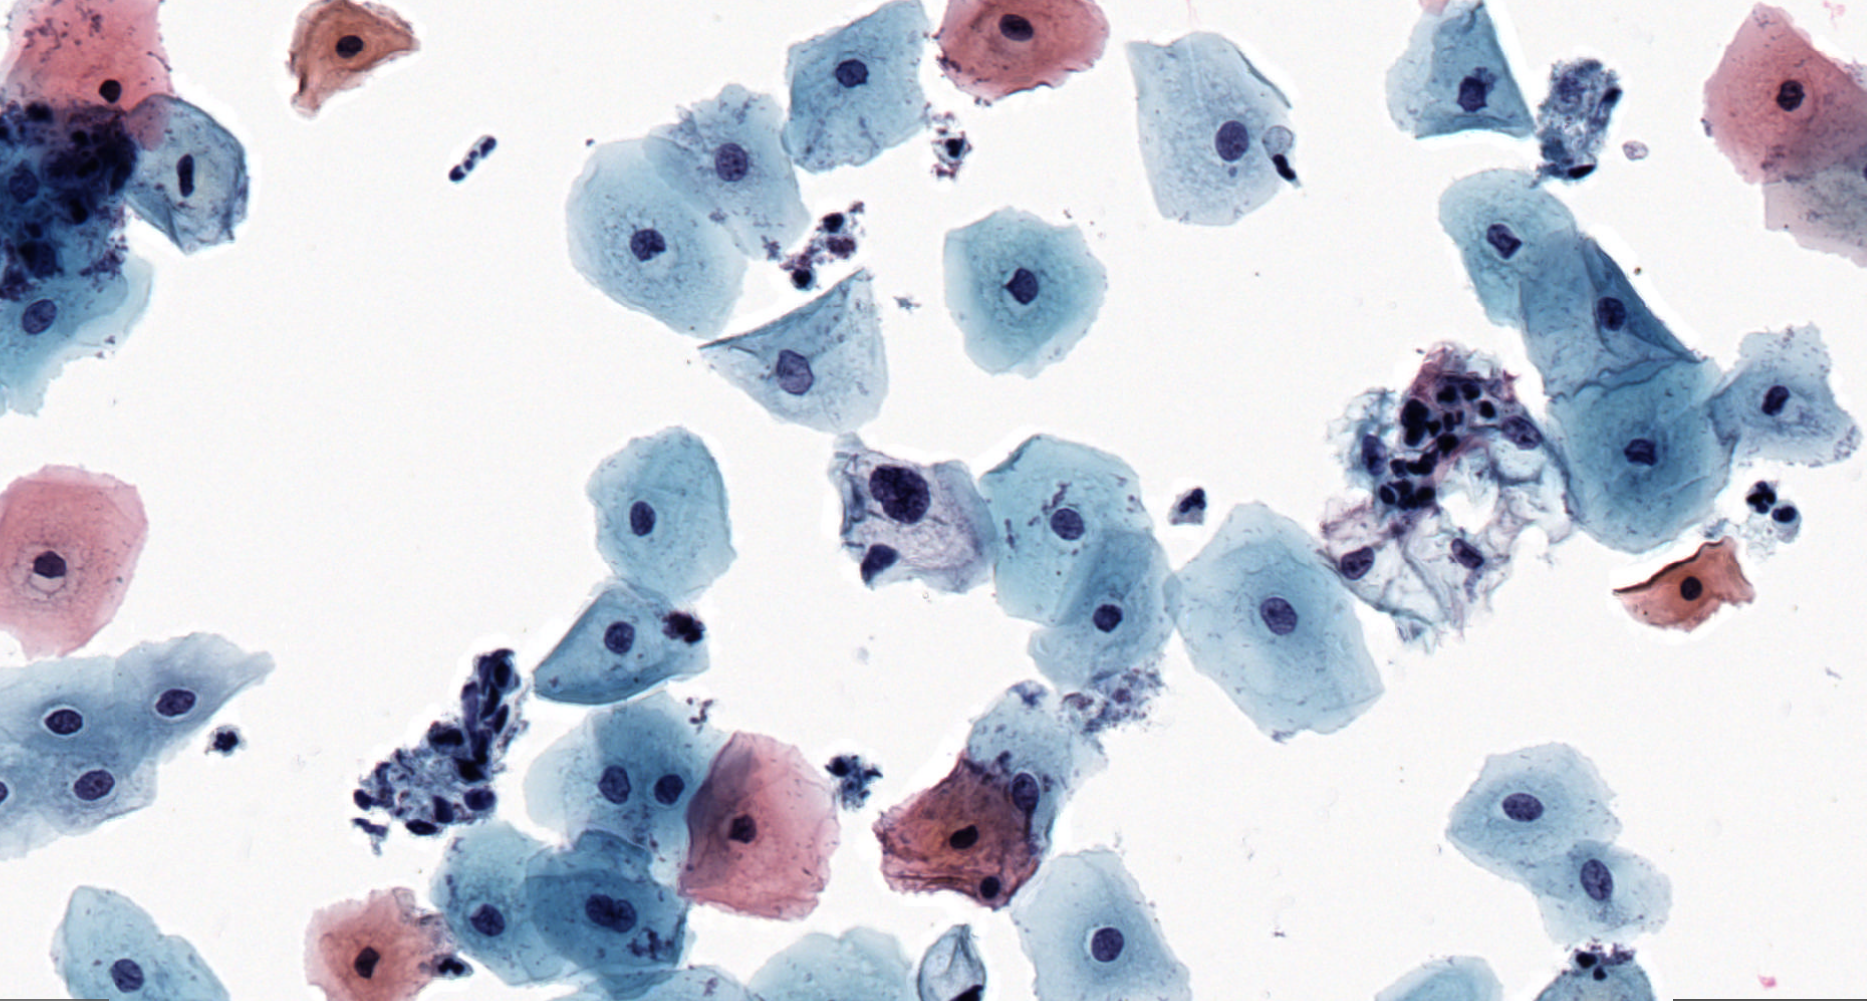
Cervical Pap test under the microscope.
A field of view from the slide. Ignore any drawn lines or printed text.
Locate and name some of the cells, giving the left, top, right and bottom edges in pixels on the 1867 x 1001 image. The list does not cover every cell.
- left=5, top=622, right=300, bottom=838: squamous cell(s) with repair
- left=654, top=711, right=882, bottom=941: superficial squamous cell(s)
- left=790, top=426, right=1039, bottom=622: LSIL
- left=1426, top=731, right=1688, bottom=954: endocervical cells with repair
- left=1609, top=498, right=1773, bottom=666: superficial squamous cell(s)